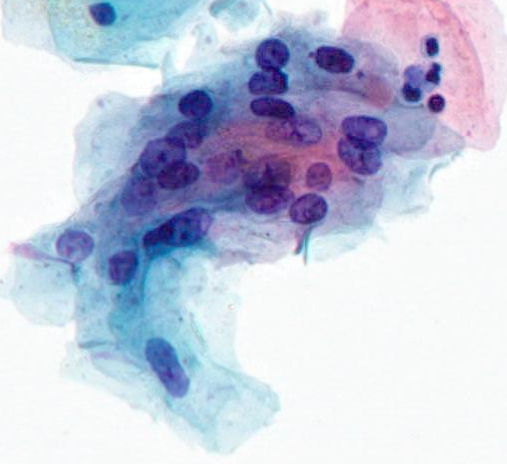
Pap test, light microscopy.
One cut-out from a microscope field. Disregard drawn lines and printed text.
Atypical squamous cells of undetermined significance (ASC-US).